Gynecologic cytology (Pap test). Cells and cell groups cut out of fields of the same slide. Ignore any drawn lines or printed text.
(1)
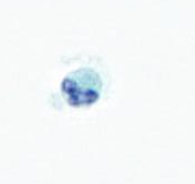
The finding here is neutrophil(s).
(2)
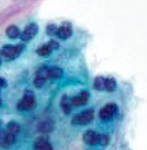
This shows neutrophil(s).
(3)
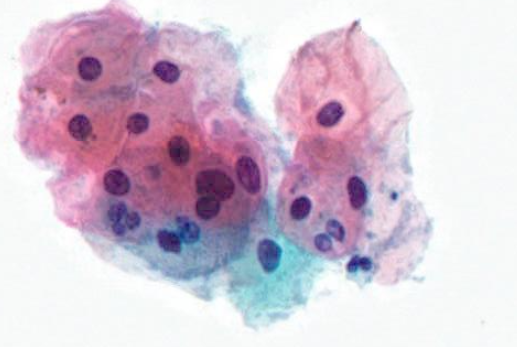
Seen here: ASC-US (category: epithelial cell abnormality, squamous).
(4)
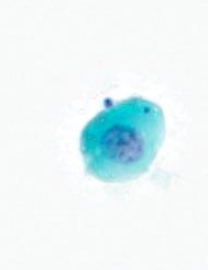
Seen here: squamous metaplasia (category: non-neoplastic finding).
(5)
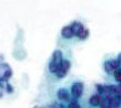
This shows neutrophil(s).